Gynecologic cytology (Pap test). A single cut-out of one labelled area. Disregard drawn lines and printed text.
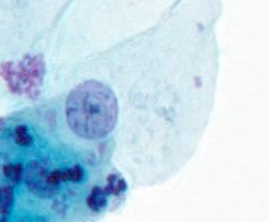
Atypical squamous cells of undetermined significance (ASC-US). Category: epithelial cell abnormality, squamous.